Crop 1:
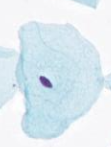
Pap test, light microscopy.
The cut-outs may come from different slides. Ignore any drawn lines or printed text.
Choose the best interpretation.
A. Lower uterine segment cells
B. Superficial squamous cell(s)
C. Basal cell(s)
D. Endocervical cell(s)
B. Superficial squamous cell(s)
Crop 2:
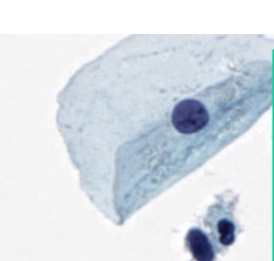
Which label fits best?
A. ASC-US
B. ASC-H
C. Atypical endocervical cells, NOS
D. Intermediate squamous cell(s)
D. Intermediate squamous cell(s)
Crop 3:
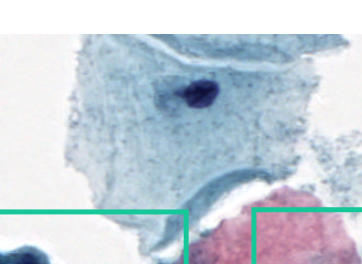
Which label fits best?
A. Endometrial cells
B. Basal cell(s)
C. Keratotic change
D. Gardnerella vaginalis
D. Gardnerella vaginalis